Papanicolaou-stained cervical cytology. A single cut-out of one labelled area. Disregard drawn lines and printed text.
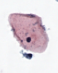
The finding here is superficial squamous cell(s).